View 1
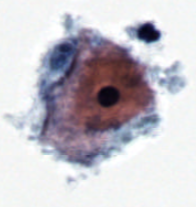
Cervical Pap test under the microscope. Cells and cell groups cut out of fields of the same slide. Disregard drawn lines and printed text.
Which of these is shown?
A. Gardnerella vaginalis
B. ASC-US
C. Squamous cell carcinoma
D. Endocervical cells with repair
A. Gardnerella vaginalis
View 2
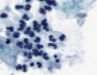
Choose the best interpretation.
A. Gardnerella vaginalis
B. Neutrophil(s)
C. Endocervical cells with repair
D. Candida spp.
B. Neutrophil(s)
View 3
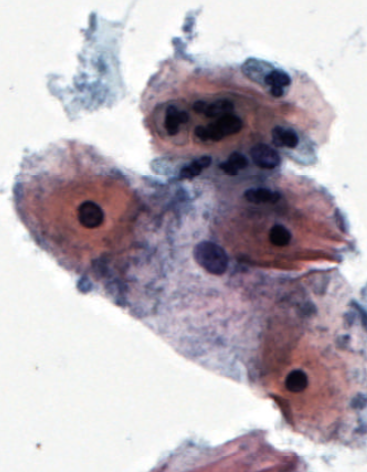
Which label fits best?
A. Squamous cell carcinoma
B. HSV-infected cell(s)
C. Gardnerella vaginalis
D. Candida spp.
C. Gardnerella vaginalis